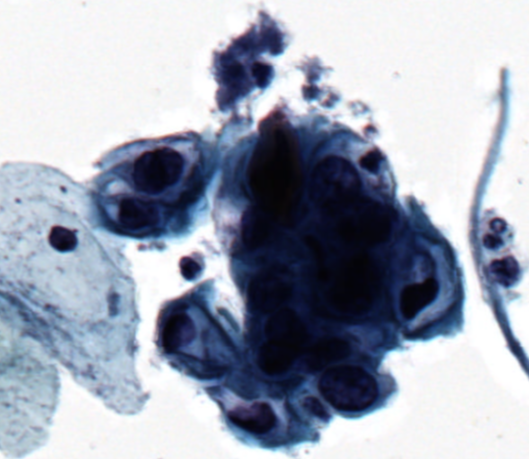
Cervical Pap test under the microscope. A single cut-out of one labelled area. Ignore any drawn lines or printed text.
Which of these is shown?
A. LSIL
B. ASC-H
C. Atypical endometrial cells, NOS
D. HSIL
A. LSIL